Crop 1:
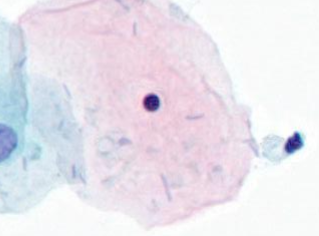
Cervical cytology, Papanicolaou stain.
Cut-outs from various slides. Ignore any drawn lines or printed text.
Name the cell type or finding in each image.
Interpretation: superficial squamous cell(s).
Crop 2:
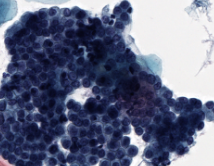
This shows endocervical glandular cell(s).
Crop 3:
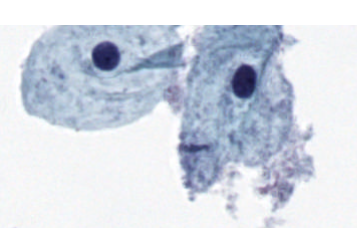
Intermediate squamous cell(s). Category: normal cellular component.
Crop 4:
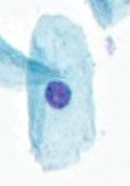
Intermediate squamous cell(s). Category: normal cellular component.
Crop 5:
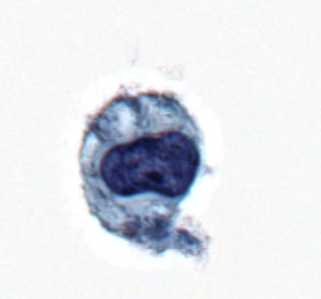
The finding here is atypical glandular cells, favor neoplastic.
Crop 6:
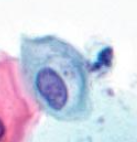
Read as low-grade squamous intraepithelial lesion (LSIL).